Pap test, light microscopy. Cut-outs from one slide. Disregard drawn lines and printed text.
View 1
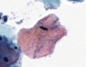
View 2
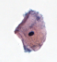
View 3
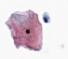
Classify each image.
View 1: superficial squamous cell(s)
View 2: superficial squamous cell(s)
View 3: superficial squamous cell(s)